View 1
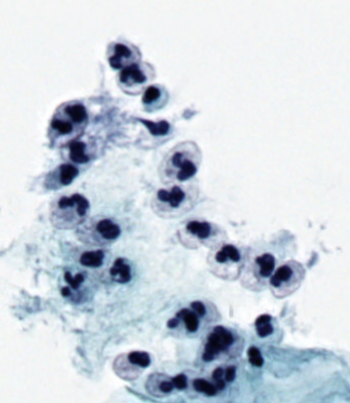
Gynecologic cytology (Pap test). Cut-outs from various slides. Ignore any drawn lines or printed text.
This shows polymorphonuclear neutrophil(s).
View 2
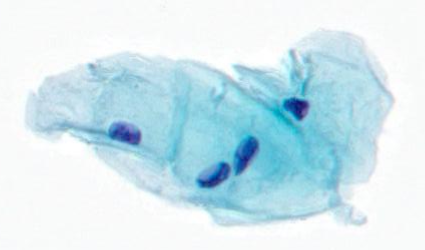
This shows intermediate squamous cell(s).
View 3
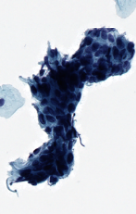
Interpretation: endocervical glandular cell(s).
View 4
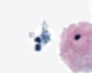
Read as Trichomonas vaginalis.
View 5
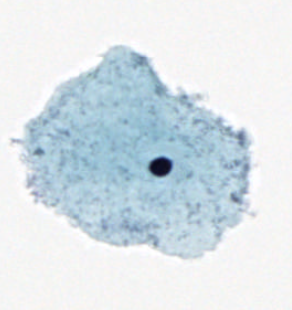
Superficial squamous cell(s). Category: normal cellular component.